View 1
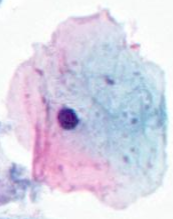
Papanicolaou-stained cervical cytology.
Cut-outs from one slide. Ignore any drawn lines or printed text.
Superficial squamous cell(s).
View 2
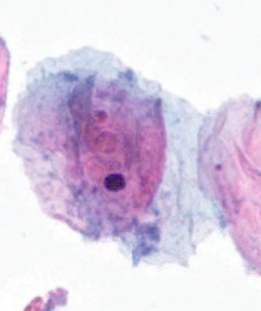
Read as shift in flora suggestive of bacterial vaginosis.
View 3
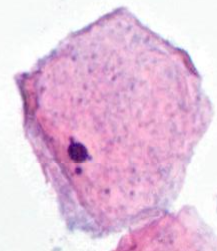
Superficial squamous cell(s). Category: normal cellular component.
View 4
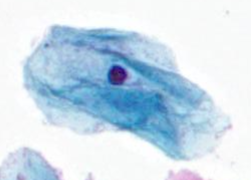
Superficial squamous cell(s).
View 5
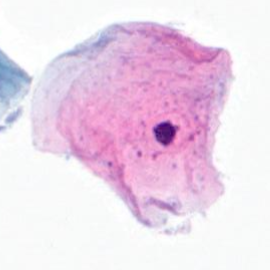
Interpretation: superficial squamous cell(s).
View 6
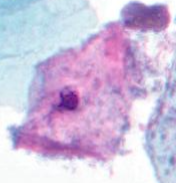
Shift in flora suggestive of bacterial vaginosis.
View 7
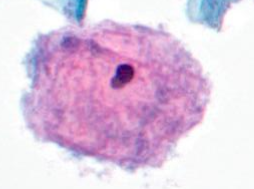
Shift in flora suggestive of bacterial vaginosis. Category: organism.
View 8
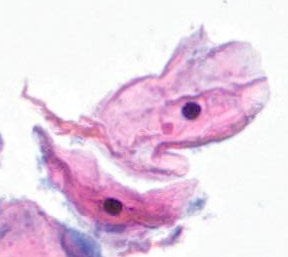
The finding here is superficial squamous cell(s).